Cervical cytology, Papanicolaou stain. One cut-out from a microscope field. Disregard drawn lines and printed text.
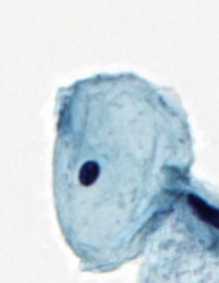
Intermediate squamous cell(s).